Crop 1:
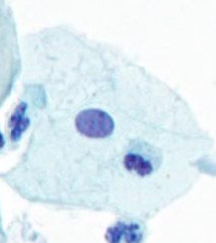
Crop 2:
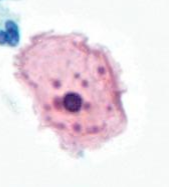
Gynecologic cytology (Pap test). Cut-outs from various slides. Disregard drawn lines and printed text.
Crop 1: intermediate squamous cell(s)
Crop 2: superficial squamous cell(s)